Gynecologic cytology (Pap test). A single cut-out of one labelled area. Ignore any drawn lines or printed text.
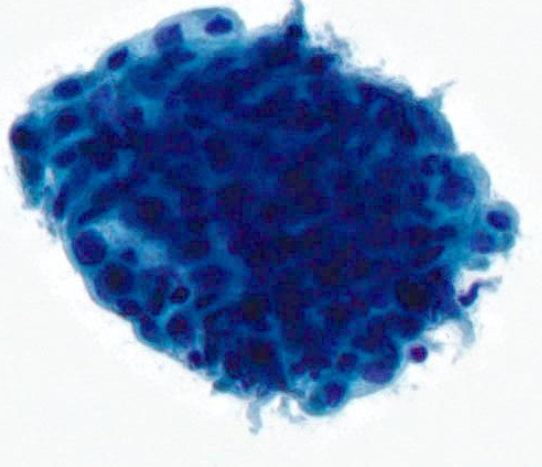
Parabasal cell(s).